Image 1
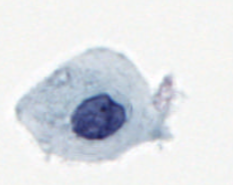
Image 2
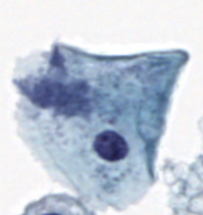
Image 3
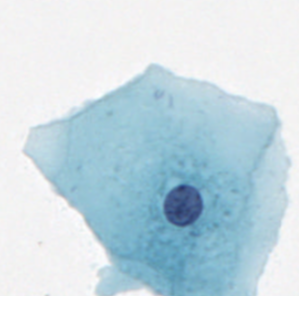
Pap test, light microscopy.
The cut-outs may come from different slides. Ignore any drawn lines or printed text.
{"image_1": "ASC-US", "image_2": "intermediate squamous cell(s)", "image_3": "intermediate squamous cell(s)"}